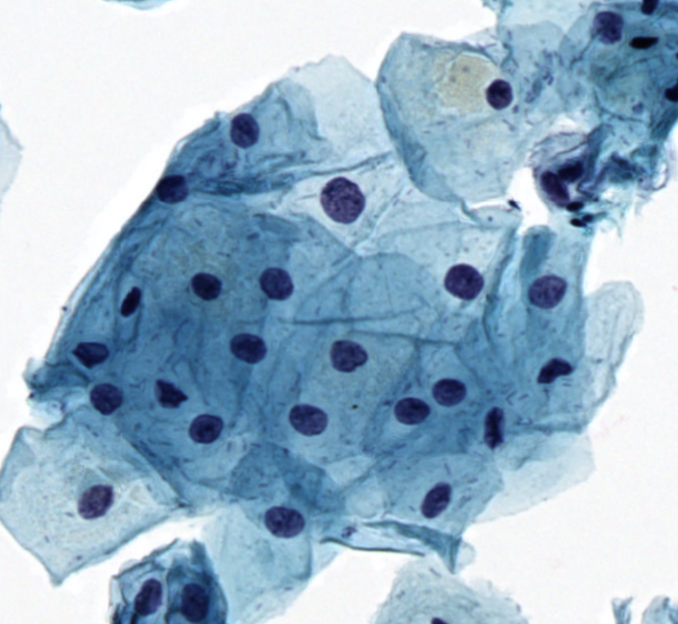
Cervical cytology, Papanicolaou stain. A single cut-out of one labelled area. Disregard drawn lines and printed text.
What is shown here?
Intermediate squamous cell(s).